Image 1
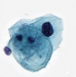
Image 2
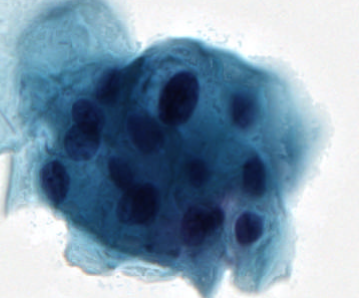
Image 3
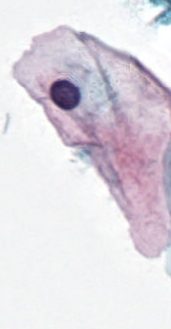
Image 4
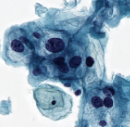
Cervical Pap test under the microscope.
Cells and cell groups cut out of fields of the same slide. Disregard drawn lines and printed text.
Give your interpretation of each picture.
Image 1: low-grade squamous intraepithelial lesion (LSIL)
Image 2: low-grade squamous intraepithelial lesion (LSIL)
Image 3: superficial squamous cell(s)
Image 4: low-grade squamous intraepithelial lesion (LSIL)